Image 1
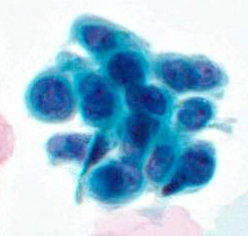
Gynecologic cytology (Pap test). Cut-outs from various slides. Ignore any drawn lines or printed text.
Finding: high-grade squamous intraepithelial lesion (HSIL)
Category: epithelial cell abnormality, squamous
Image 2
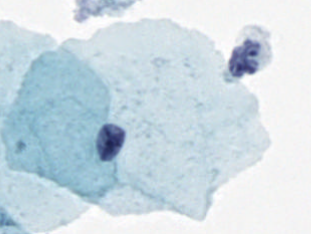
Finding: intermediate squamous cell(s)
Category: normal cellular component
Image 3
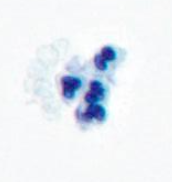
Finding: neutrophil(s)
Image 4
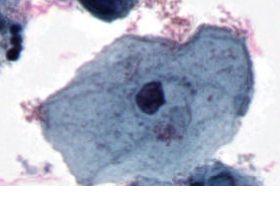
Finding: intermediate squamous cell(s)
Category: normal cellular component
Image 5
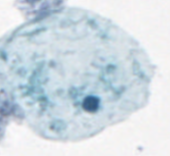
Finding: superficial squamous cell(s)
Category: normal cellular component